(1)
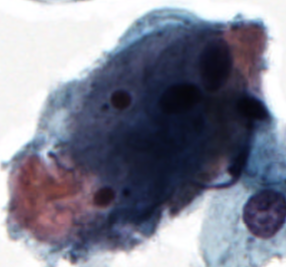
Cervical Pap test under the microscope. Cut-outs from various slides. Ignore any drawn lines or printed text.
{"finding": "Gardnerella vaginalis", "category": "organism"}
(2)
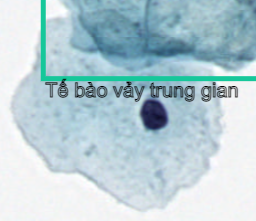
{"finding": "intermediate squamous cell(s)", "category": "normal cellular component"}
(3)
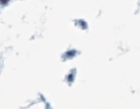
{"finding": "Trichomonas vaginalis", "category": "organism"}
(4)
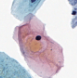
{"finding": "superficial squamous cell(s)", "category": "normal cellular component"}
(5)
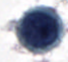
{"finding": "atypical glandular cells, NOS", "category": "epithelial cell abnormality, glandular"}
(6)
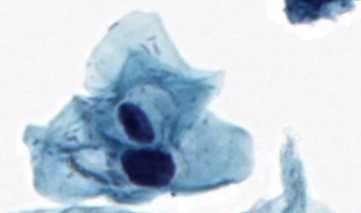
{"finding": "LSIL", "category": "epithelial cell abnormality, squamous"}
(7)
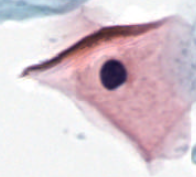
{"finding": "superficial squamous cell(s)", "category": "normal cellular component"}
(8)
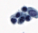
{"finding": "endocervical cell(s)", "category": "normal cellular component"}